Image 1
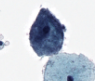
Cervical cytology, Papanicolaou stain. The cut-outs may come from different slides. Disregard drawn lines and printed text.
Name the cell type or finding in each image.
Shift in flora suggestive of bacterial vaginosis.
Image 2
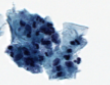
Read as polymorphonuclear neutrophil(s).
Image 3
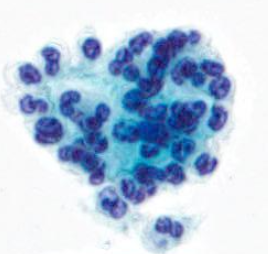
This shows polymorphonuclear neutrophil(s).
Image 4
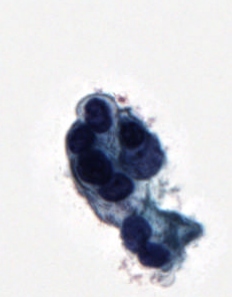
This shows atypical glandular cells, NOS.